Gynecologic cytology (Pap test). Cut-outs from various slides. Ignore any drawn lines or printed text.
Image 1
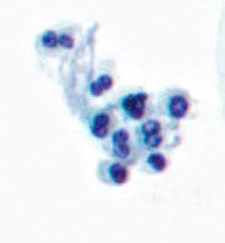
{"finding": "neutrophil(s)"}
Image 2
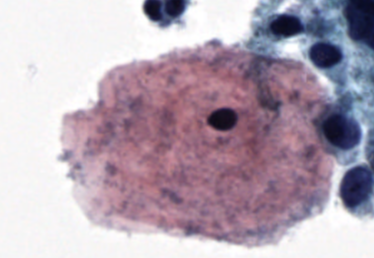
{"finding": "superficial squamous cell(s)", "category": "normal cellular component"}
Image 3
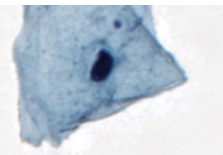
{"finding": "intermediate squamous cell(s)", "category": "normal cellular component"}
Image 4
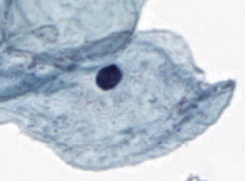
{"finding": "superficial squamous cell(s)", "category": "normal cellular component"}
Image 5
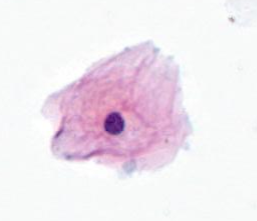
{"finding": "superficial squamous cell(s)", "category": "normal cellular component"}
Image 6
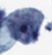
{"finding": "Gardnerella vaginalis", "category": "organism"}